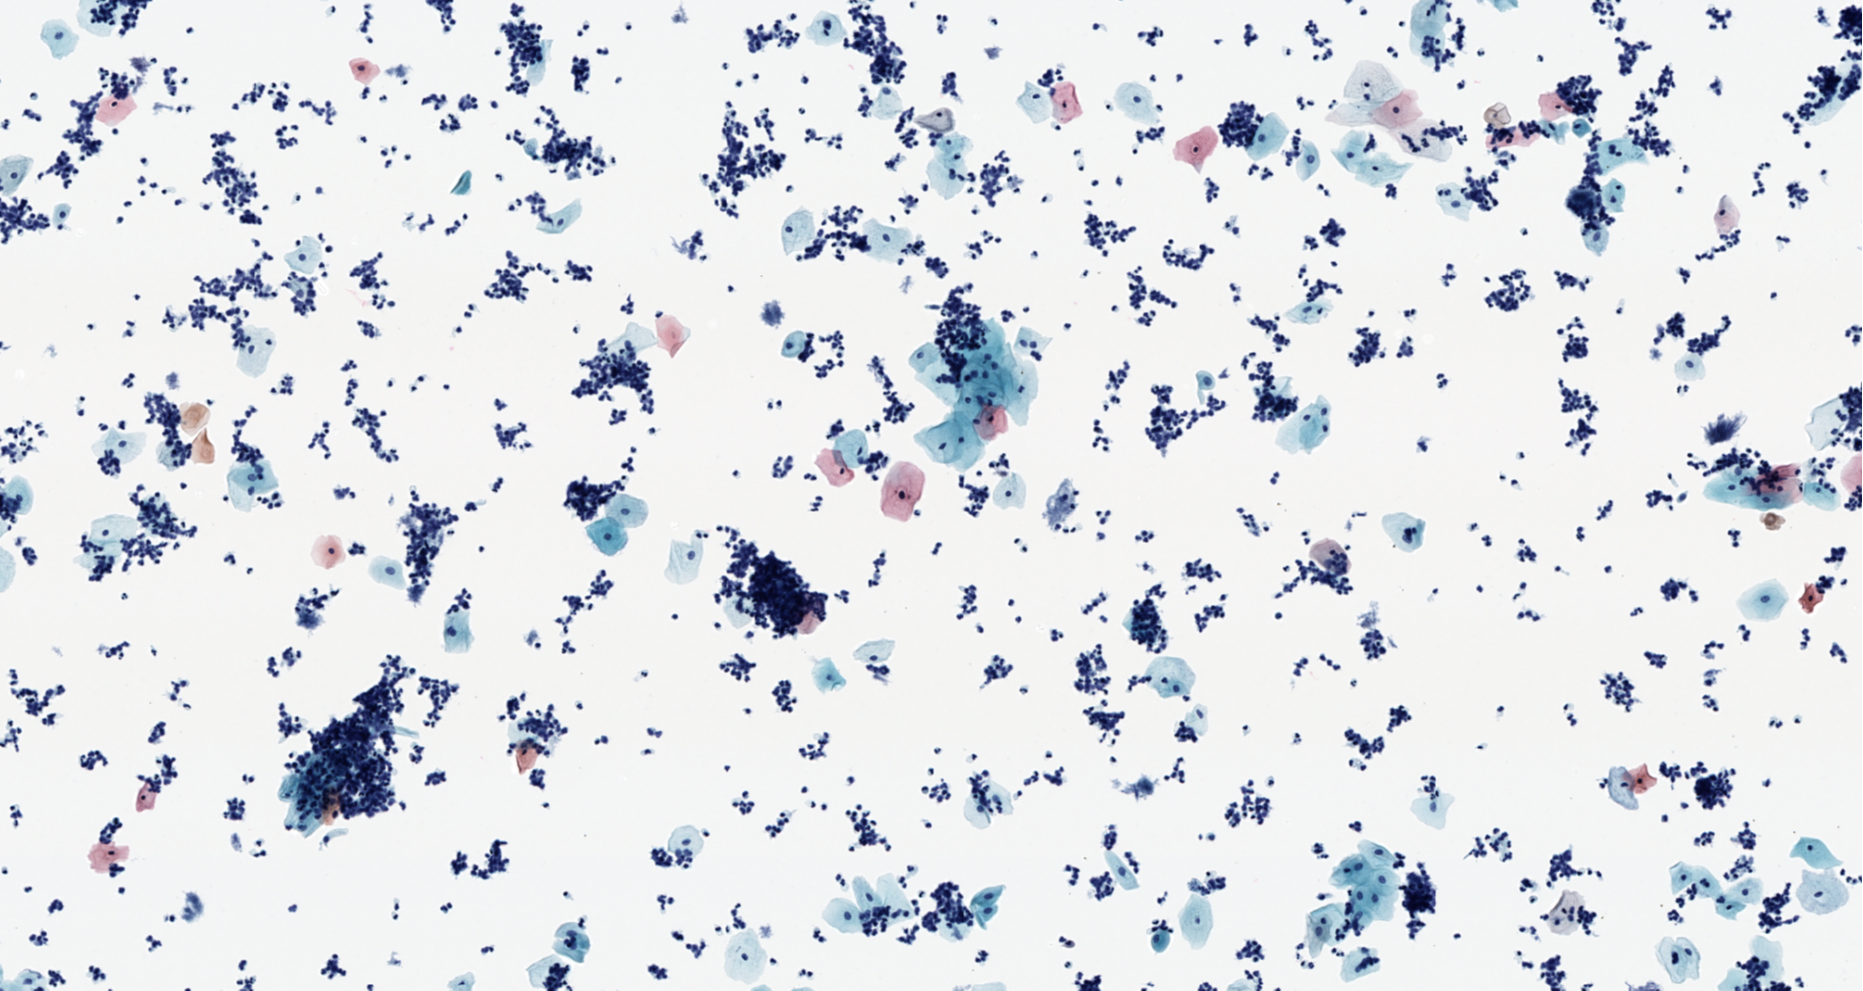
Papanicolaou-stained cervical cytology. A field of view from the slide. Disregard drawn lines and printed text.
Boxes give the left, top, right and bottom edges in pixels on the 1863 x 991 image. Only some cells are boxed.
1. Neutrophil(s): left=74, top=735, right=116, bottom=803
2. Neutrophil(s): left=201, top=129, right=265, bottom=225
3. Neutrophil(s): left=521, top=335, right=676, bottom=429
4. Neutrophil(s): left=1114, top=580, right=1175, bottom=670
5. Neutrophil(s): left=1143, top=365, right=1208, bottom=459
6. Neutrophil(s): left=1302, top=293, right=1425, bottom=394
7. Neutrophil(s): left=1672, top=711, right=1760, bottom=821
8. Actinomyces spp.: left=1689, top=386, right=1760, bottom=447